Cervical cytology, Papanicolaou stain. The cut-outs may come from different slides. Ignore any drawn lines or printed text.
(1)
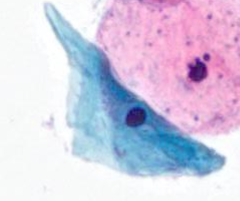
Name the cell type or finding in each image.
Seen here: superficial squamous cell(s) (category: normal cellular component).
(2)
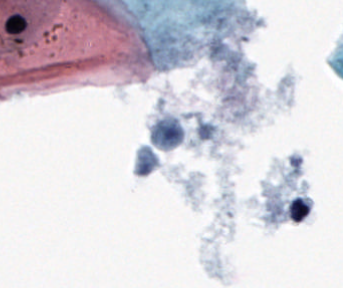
Trichomonas vaginalis. Category: organism.